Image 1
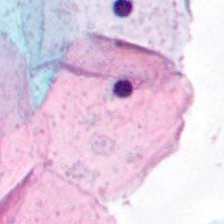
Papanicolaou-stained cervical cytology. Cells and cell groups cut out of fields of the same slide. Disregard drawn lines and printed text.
Superficial squamous cell(s).
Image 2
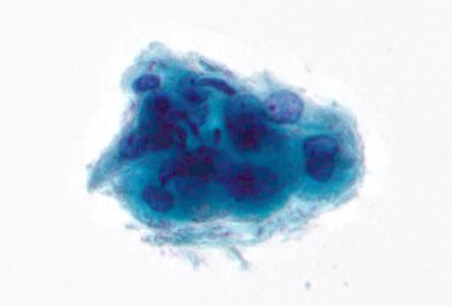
Cell(s) infected with herpes simplex virus (HSV).
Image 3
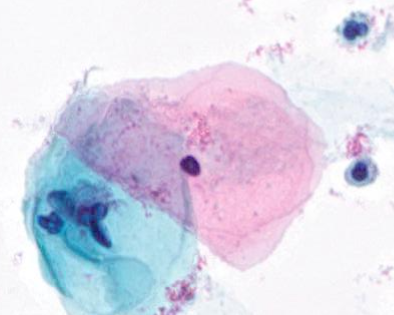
Superficial squamous cell(s).
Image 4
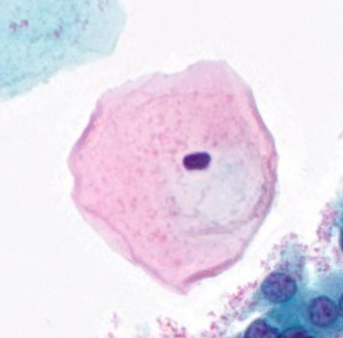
Seen here: superficial squamous cell(s) (category: normal cellular component).